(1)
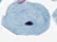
Papanicolaou-stained cervical cytology.
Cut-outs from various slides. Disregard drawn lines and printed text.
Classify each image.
Superficial squamous cell(s). Category: normal cellular component.
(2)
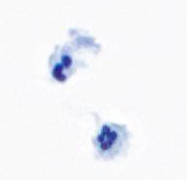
Interpretation: polymorphonuclear neutrophil(s).
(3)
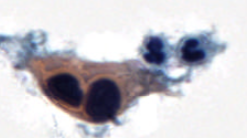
HSIL. Category: epithelial cell abnormality, squamous.
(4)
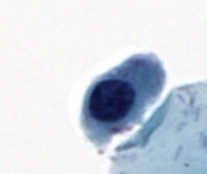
The finding here is parabasal cell(s).
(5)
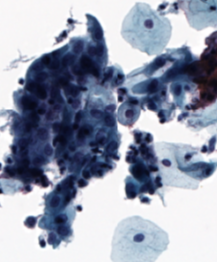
Read as squamous metaplasia.